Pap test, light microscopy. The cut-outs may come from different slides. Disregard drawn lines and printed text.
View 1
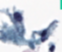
Finding: endocervical cell(s)
Category: normal cellular component
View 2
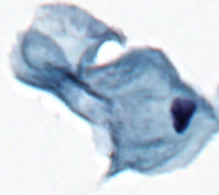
Finding: superficial squamous cell(s)
Category: normal cellular component
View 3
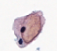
Finding: superficial squamous cell(s)
Category: normal cellular component